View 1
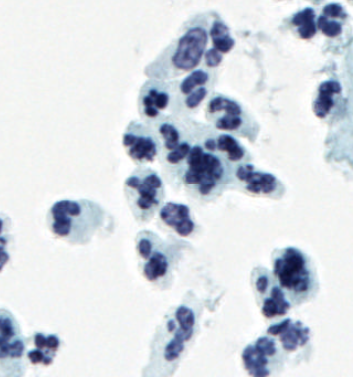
Papanicolaou-stained cervical cytology.
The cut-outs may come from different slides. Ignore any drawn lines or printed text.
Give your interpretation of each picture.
Interpretation: polymorphonuclear neutrophil(s).
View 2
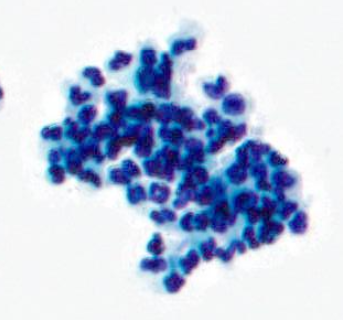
Interpretation: polymorphonuclear neutrophil(s).
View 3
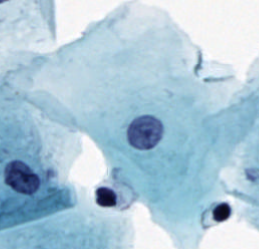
The finding here is intermediate squamous cell(s).
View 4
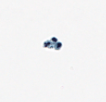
Interpretation: polymorphonuclear neutrophil(s).
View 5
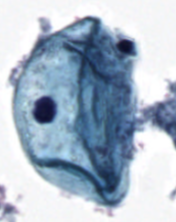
Seen here: ASC-US (category: epithelial cell abnormality, squamous).
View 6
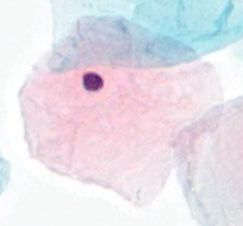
Interpretation: superficial squamous cell(s).